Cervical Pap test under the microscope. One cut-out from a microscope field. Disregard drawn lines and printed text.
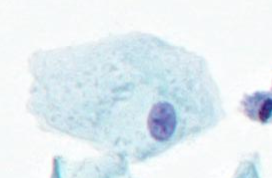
Intermediate squamous cell(s). Category: normal cellular component.